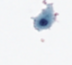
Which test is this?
Gynecologic cytology (Pap test).
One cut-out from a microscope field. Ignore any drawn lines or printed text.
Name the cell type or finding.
Parabasal cell(s).